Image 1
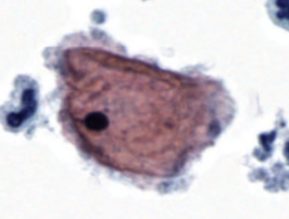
Gynecologic cytology (Pap test).
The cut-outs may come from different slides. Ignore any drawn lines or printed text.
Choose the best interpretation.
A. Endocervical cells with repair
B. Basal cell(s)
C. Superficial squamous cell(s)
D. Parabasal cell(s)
C. Superficial squamous cell(s)
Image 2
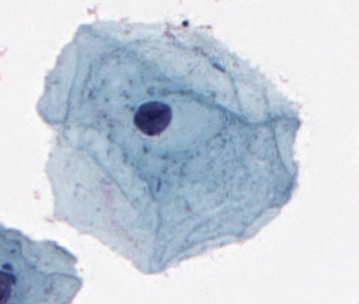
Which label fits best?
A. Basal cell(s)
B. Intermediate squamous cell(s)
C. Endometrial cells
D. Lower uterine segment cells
B. Intermediate squamous cell(s)
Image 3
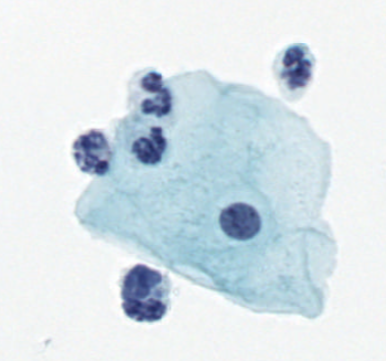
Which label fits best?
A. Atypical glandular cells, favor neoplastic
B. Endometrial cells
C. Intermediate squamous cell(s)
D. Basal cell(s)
C. Intermediate squamous cell(s)